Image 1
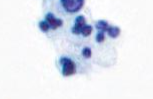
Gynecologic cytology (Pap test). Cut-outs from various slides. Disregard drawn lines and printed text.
{"finding": "neutrophil(s)"}
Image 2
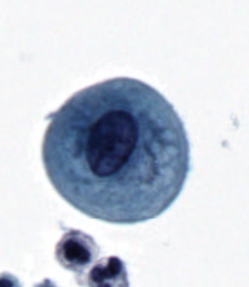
{"finding": "parabasal cell(s)", "category": "normal cellular component"}
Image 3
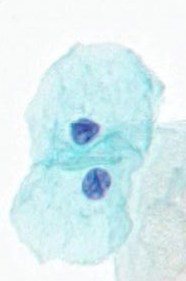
{"finding": "intermediate squamous cell(s)", "category": "normal cellular component"}
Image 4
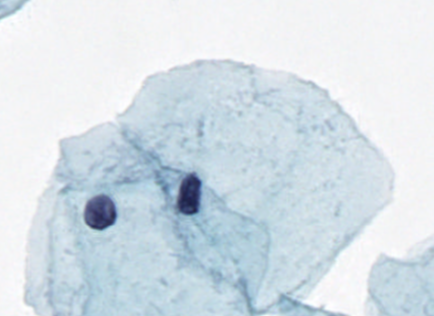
{"finding": "intermediate squamous cell(s)", "category": "normal cellular component"}
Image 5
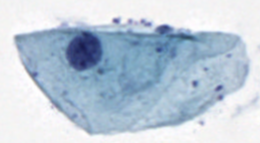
{"finding": "intermediate squamous cell(s)", "category": "normal cellular component"}
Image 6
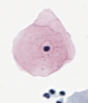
{"finding": "superficial squamous cell(s)", "category": "normal cellular component"}
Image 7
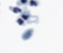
{"finding": "Trichomonas vaginalis", "category": "organism"}
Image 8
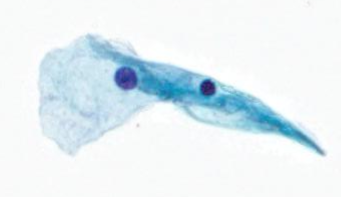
{"finding": "intermediate squamous cell(s)", "category": "normal cellular component"}